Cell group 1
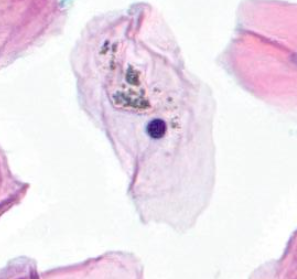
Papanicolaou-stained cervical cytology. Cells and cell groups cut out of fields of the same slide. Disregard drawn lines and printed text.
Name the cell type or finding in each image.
Superficial squamous cell(s). Category: normal cellular component.
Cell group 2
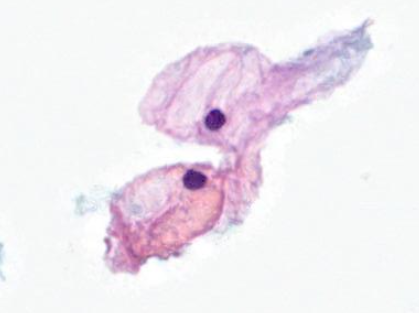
Superficial squamous cell(s).
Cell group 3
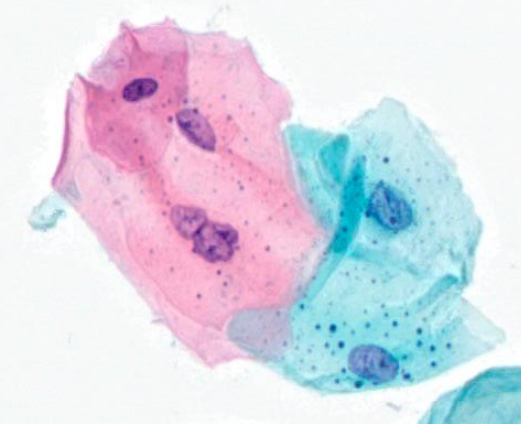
Seen here: ASC-US (category: epithelial cell abnormality, squamous).
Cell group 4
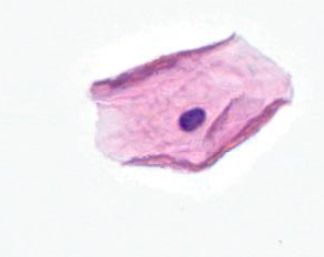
This shows superficial squamous cell(s).
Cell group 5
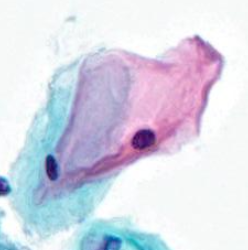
Superficial squamous cell(s). Category: normal cellular component.
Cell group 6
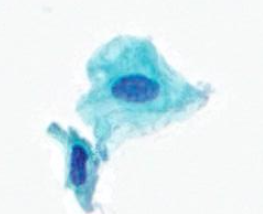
LSIL.